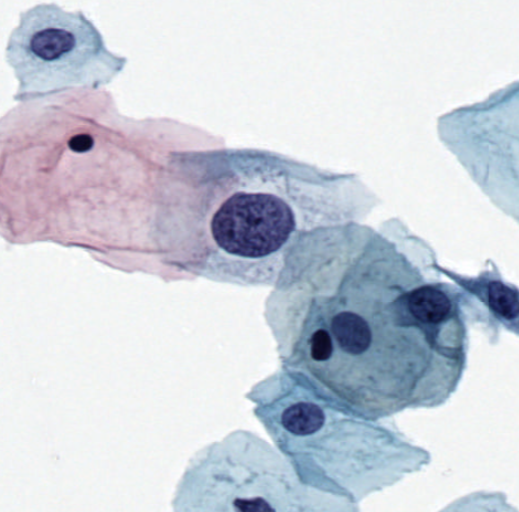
Papanicolaou-stained cervical cytology.
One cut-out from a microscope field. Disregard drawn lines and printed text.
{"finding": "LSIL", "category": "epithelial cell abnormality, squamous"}